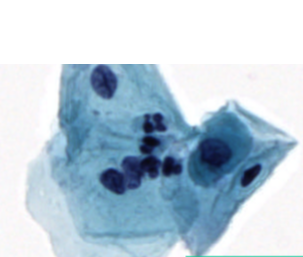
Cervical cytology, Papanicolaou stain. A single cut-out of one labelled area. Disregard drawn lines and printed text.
The finding here is intermediate squamous cell(s).